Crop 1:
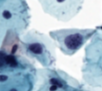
Cervical cytology, Papanicolaou stain.
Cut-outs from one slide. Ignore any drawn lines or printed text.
LSIL. Category: epithelial cell abnormality, squamous.
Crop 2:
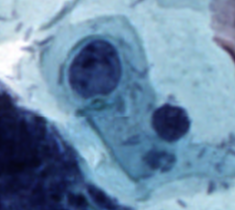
This shows atypical squamous cells of undetermined significance (ASC-US).
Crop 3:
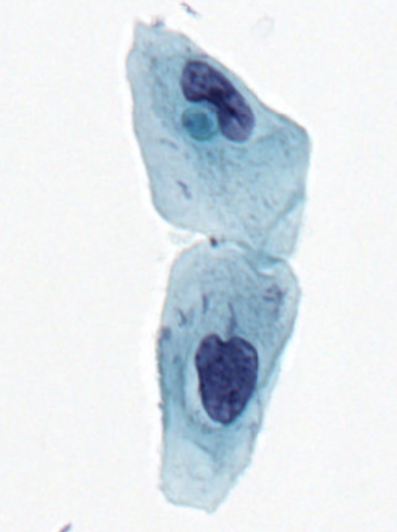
This shows LSIL.
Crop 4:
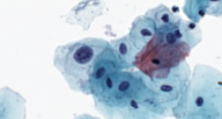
This shows LSIL.
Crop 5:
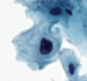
Seen here: LSIL (category: epithelial cell abnormality, squamous).
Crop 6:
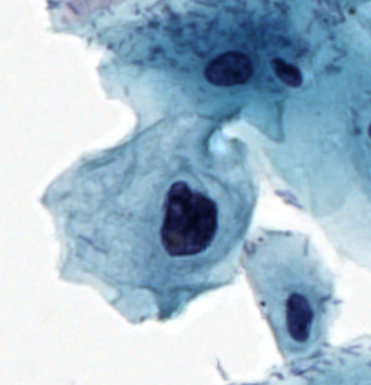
LSIL. Category: epithelial cell abnormality, squamous.
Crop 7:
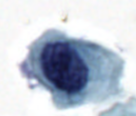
Seen here: LSIL (category: epithelial cell abnormality, squamous).
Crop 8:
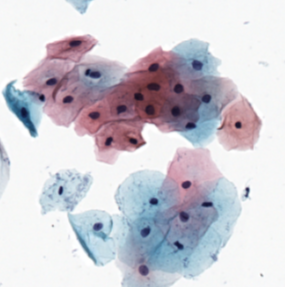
Read as superficial squamous cell(s).